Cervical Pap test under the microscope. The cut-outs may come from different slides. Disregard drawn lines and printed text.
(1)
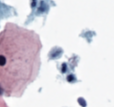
Finding: Trichomonas vaginalis
Category: organism
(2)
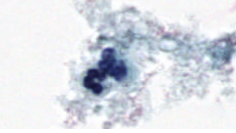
Finding: polymorphonuclear neutrophil(s)